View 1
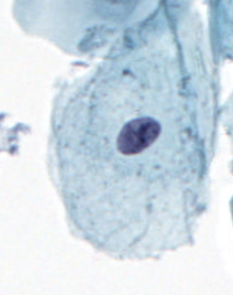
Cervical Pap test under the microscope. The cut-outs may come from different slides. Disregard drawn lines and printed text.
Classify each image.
Read as intermediate squamous cell(s).
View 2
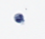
The finding here is neutrophil(s).
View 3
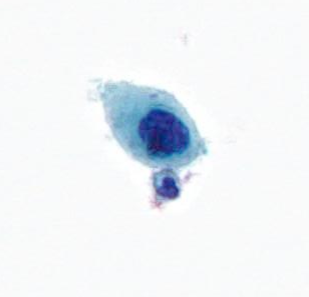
ASC-H.
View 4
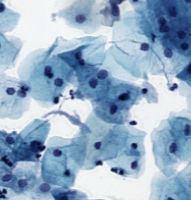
The finding here is Candida spp.